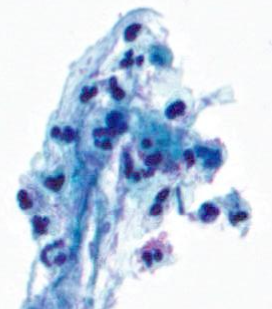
Papanicolaou-stained cervical cytology.
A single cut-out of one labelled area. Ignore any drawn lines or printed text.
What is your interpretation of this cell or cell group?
This shows neutrophil(s).